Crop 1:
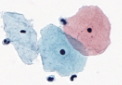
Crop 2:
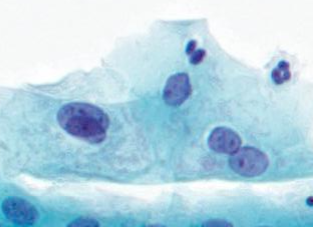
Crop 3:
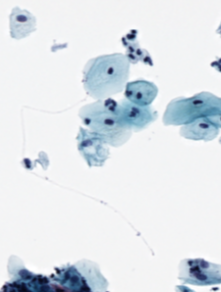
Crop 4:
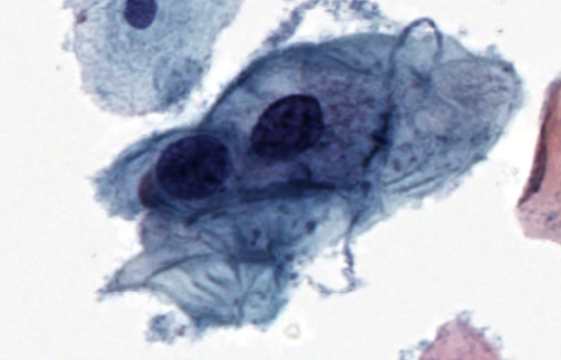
Cervical Pap test under the microscope.
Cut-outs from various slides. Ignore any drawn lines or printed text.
Crop 1: superficial squamous cell(s)
Crop 2: intermediate squamous cell(s)
Crop 3: Candida spp.
Crop 4: low-grade squamous intraepithelial lesion (LSIL)